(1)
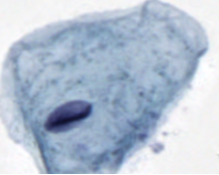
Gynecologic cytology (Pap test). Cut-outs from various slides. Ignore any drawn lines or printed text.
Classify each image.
Superficial squamous cell(s).
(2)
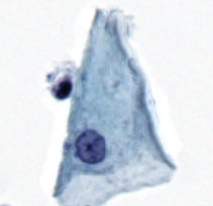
The finding here is intermediate squamous cell(s).
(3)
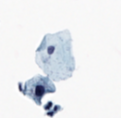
Read as intermediate squamous cell(s).